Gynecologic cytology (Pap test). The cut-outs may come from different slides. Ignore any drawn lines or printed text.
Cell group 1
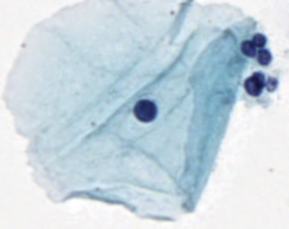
Superficial squamous cell(s). Category: normal cellular component.
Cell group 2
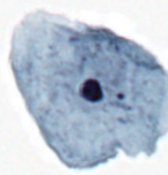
Seen here: intermediate squamous cell(s) (category: normal cellular component).
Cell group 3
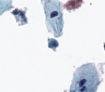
The finding here is Trichomonas vaginalis.
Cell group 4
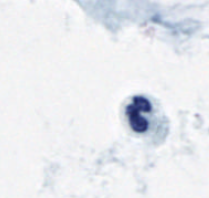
Read as polymorphonuclear neutrophil(s).
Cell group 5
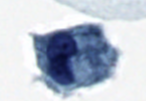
This shows endocervical cell(s).